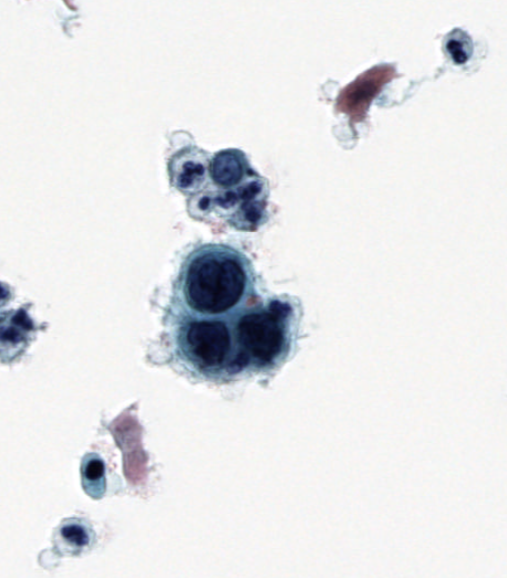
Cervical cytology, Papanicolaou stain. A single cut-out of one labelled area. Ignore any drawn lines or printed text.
Seen here: HSIL (category: epithelial cell abnormality, squamous).